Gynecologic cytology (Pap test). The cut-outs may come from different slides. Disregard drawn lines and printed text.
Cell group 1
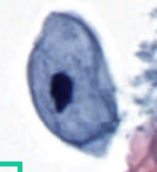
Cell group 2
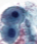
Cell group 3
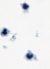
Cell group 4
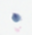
Cell group 1: intermediate squamous cell(s)
Cell group 2: squamous metaplasia
Cell group 3: polymorphonuclear neutrophil(s)
Cell group 4: Trichomonas vaginalis